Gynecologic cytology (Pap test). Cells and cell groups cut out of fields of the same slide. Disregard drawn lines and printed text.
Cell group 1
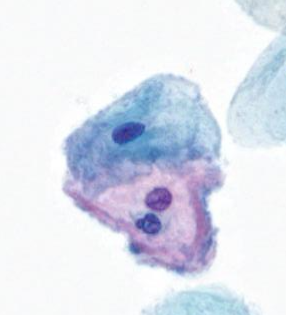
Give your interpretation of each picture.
This shows Gardnerella vaginalis.
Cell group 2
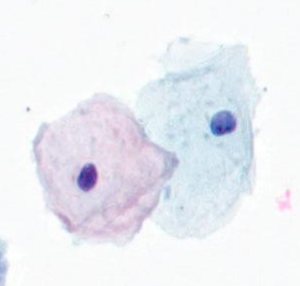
Superficial squamous cell(s). Category: normal cellular component.
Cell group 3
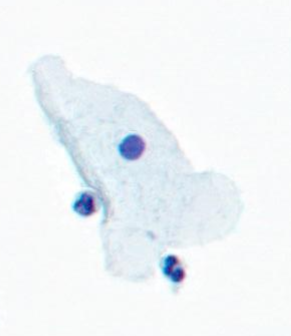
The finding here is superficial squamous cell(s).
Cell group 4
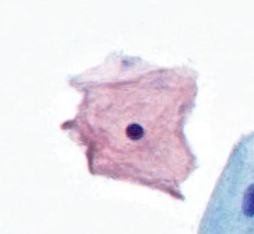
Read as superficial squamous cell(s).